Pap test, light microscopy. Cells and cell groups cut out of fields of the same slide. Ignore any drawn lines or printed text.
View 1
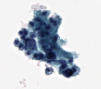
{"finding": "ASC-H", "category": "epithelial cell abnormality, squamous"}
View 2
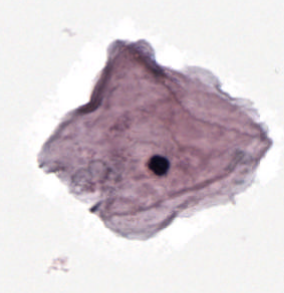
{"finding": "superficial squamous cell(s)", "category": "normal cellular component"}
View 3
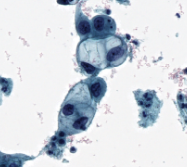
{"finding": "squamous metaplasia", "category": "non-neoplastic finding"}
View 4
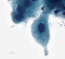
{"finding": "squamous metaplasia", "category": "non-neoplastic finding"}